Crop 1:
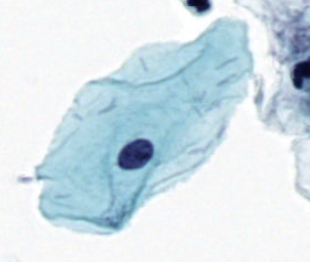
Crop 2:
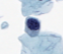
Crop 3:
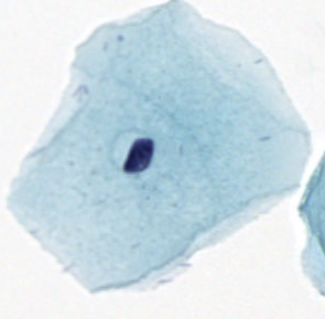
Gynecologic cytology (Pap test).
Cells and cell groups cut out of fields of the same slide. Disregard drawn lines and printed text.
Crop 1: intermediate squamous cell(s)
Crop 2: atypical squamous cells, cannot exclude HSIL (ASC-H)
Crop 3: intermediate squamous cell(s)